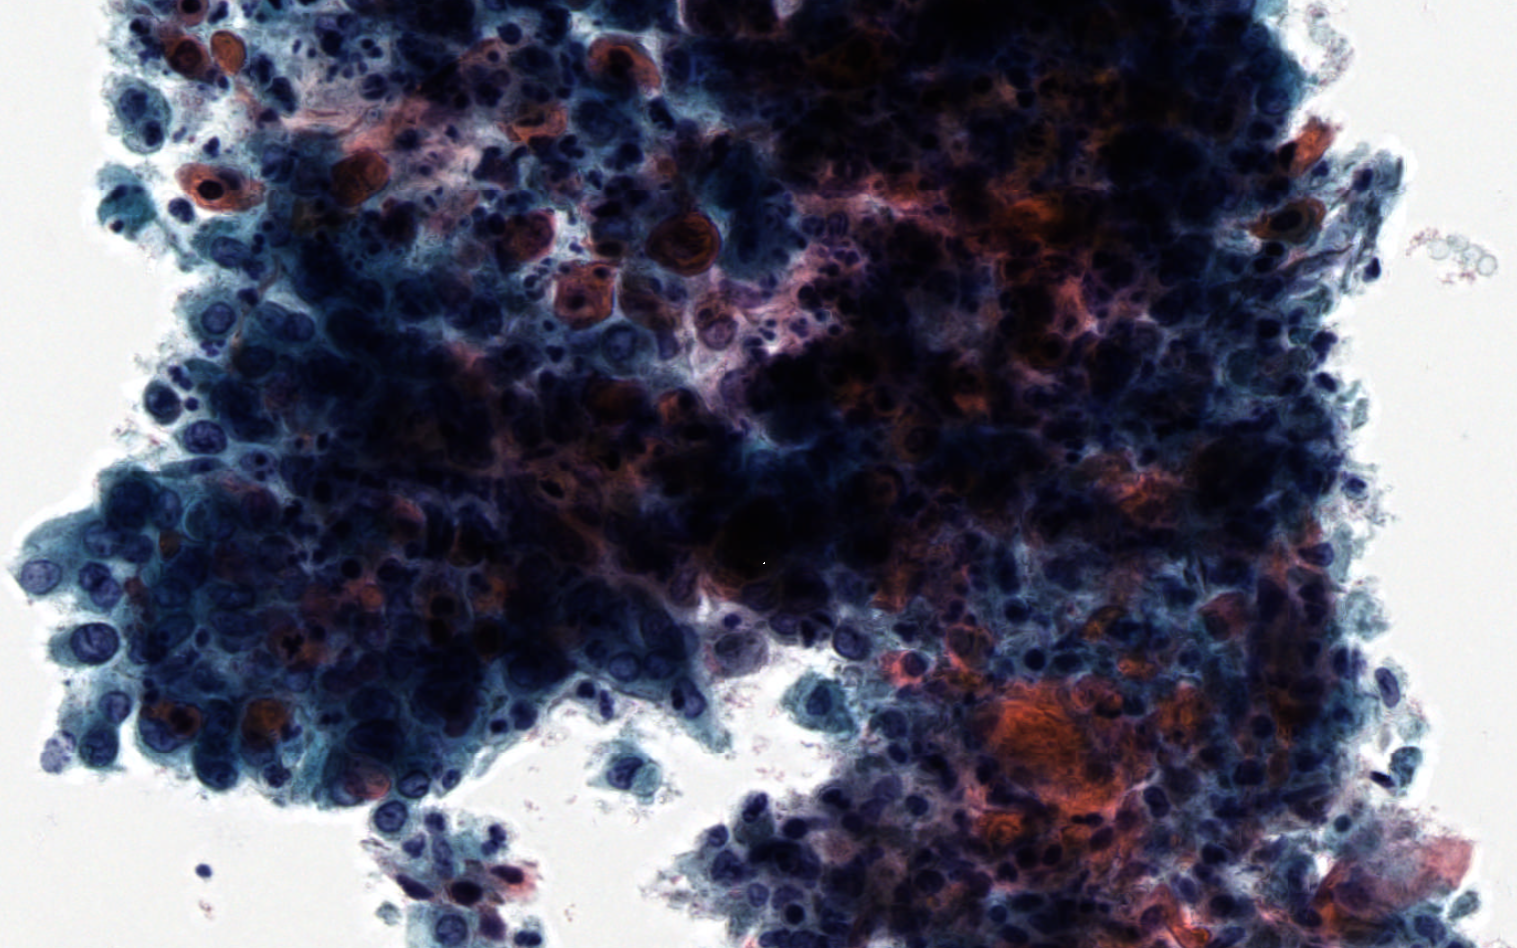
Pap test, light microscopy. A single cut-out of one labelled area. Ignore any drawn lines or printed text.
The finding here is squamous cell carcinoma (SCC).